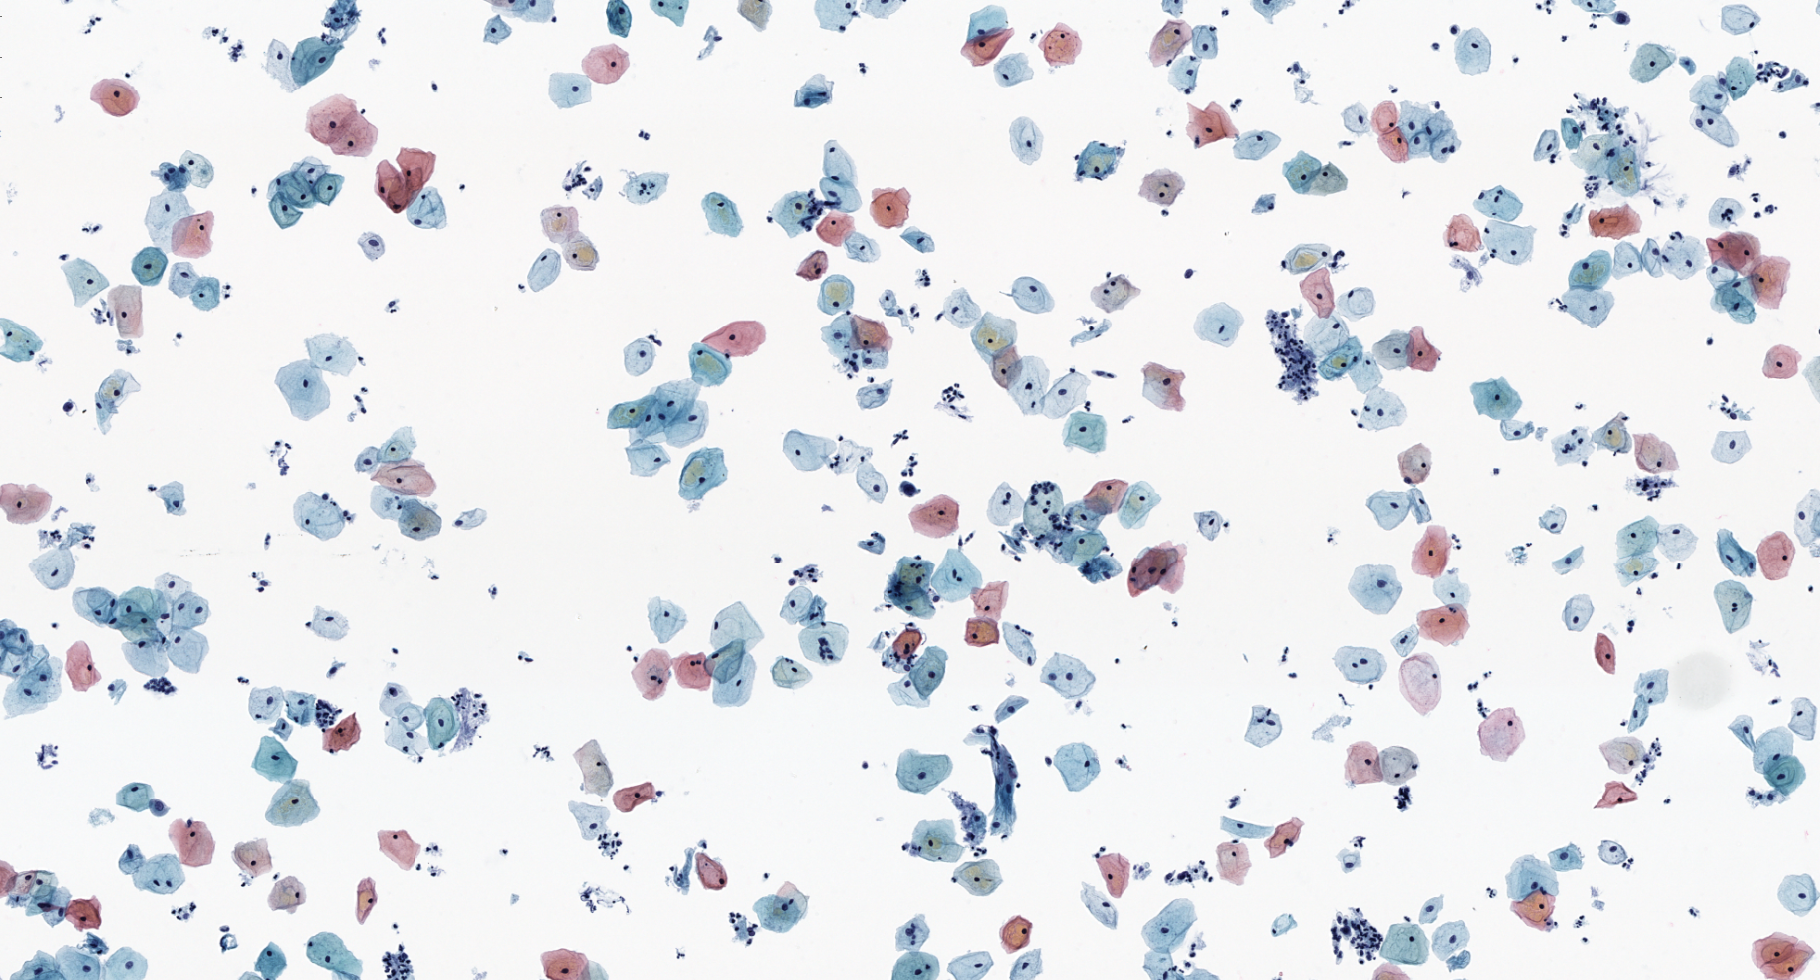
Papanicolaou-stained cervical cytology.
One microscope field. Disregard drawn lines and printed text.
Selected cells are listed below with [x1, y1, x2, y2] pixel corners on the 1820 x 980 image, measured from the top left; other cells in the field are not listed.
- [60, 628, 105, 700]: superficial squamous cell(s)
- [86, 65, 167, 147]: superficial squamous cell(s)
- [163, 204, 231, 268]: superficial squamous cell(s)
- [163, 809, 215, 869]: superficial squamous cell(s)
- [294, 84, 383, 170]: superficial squamous cell(s)
- [316, 702, 367, 764]: superficial squamous cell(s)
- [361, 128, 462, 212]: superficial squamous cell(s)
- [372, 819, 426, 872]: superficial squamous cell(s)
- [574, 34, 639, 101]: superficial squamous cell(s)
- [609, 773, 676, 817]: superficial squamous cell(s)
- [626, 637, 716, 713]: superficial squamous cell(s)
- [689, 315, 775, 366]: superficial squamous cell(s)
- [862, 171, 922, 239]: superficial squamous cell(s)
- [906, 490, 966, 542]: superficial squamous cell(s)
- [957, 16, 1017, 82]: superficial squamous cell(s)
- [964, 572, 1018, 654]: superficial squamous cell(s)
- [992, 901, 1046, 961]: superficial squamous cell(s)
- [1030, 6, 1091, 82]: superficial squamous cell(s)
- [1097, 841, 1137, 910]: superficial squamous cell(s)
- [1121, 539, 1194, 604]: superficial squamous cell(s)
- [1179, 94, 1247, 155]: superficial squamous cell(s)
- [1260, 812, 1309, 865]: superficial squamous cell(s)
- [1292, 253, 1349, 322]: superficial squamous cell(s)
- [1333, 730, 1400, 798]: superficial squamous cell(s)
- [1364, 95, 1413, 164]: superficial squamous cell(s)
- [1410, 518, 1457, 581]: superficial squamous cell(s)
- [1434, 202, 1488, 265]: superficial squamous cell(s)
- [1470, 686, 1536, 784]: superficial squamous cell(s)
- [1510, 882, 1563, 941]: superficial squamous cell(s)
- [1580, 193, 1646, 246]: superficial squamous cell(s)
- [1696, 217, 1792, 309]: superficial squamous cell(s)
- [1754, 522, 1801, 593]: superficial squamous cell(s)